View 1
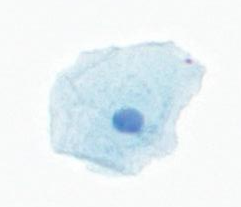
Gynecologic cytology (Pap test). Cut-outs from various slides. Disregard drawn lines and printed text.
This shows intermediate squamous cell(s).
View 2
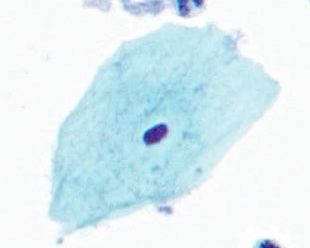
Intermediate squamous cell(s).
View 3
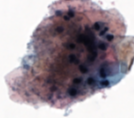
Seen here: Gardnerella vaginalis (category: organism).
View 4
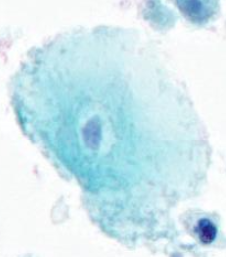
Read as squamous cell(s) with a perinuclear halo.
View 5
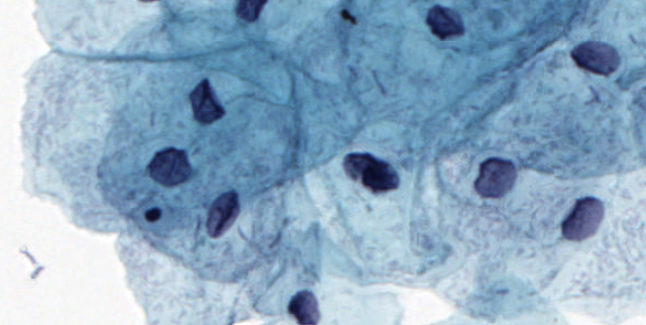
Intermediate squamous cell(s).
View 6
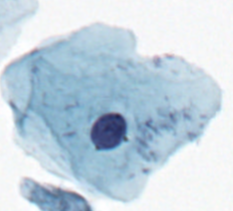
Intermediate squamous cell(s).
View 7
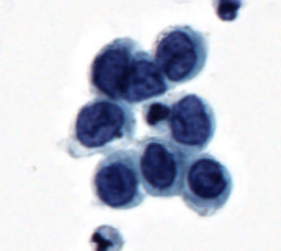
Endocervical adenocarcinoma.
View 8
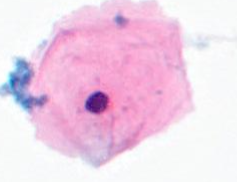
Interpretation: superficial squamous cell(s).